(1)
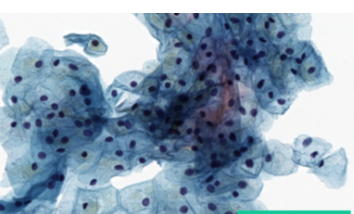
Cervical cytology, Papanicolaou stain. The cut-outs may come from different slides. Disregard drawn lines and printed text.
Seen here: intermediate squamous cell(s) (category: normal cellular component).
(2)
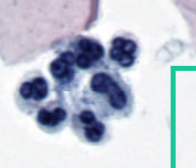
Interpretation: neutrophil(s).
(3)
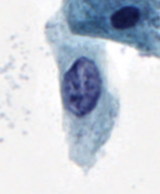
The finding here is low-grade squamous intraepithelial lesion (LSIL).
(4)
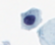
The finding here is HSIL.
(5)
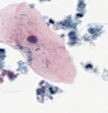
This shows superficial squamous cell(s).
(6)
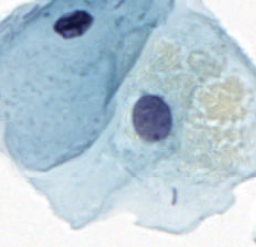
Seen here: intermediate squamous cell(s) (category: normal cellular component).